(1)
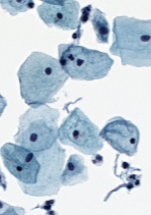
Cervical cytology, Papanicolaou stain.
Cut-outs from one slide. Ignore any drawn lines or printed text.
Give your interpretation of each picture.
Intermediate squamous cell(s).
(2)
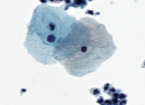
Intermediate squamous cell(s). Category: normal cellular component.
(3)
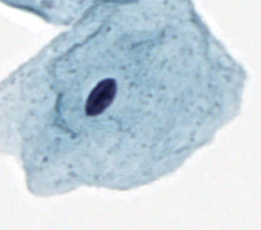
This shows intermediate squamous cell(s).
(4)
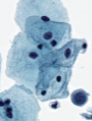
This shows intermediate squamous cell(s).
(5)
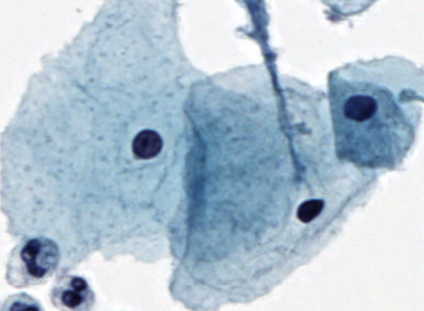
Seen here: intermediate squamous cell(s) (category: normal cellular component).